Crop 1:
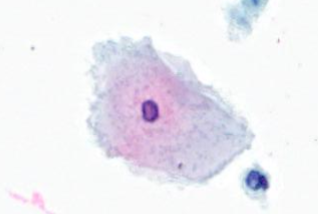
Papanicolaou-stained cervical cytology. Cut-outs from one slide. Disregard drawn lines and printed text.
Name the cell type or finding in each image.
Read as superficial squamous cell(s).
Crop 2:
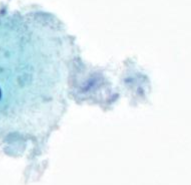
Seen here: Trichomonas vaginalis (category: organism).
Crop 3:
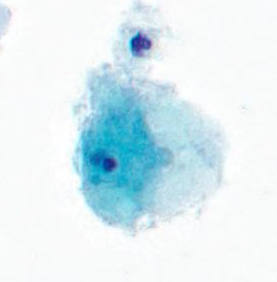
This shows Trichomonas vaginalis.
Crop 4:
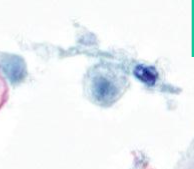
Interpretation: Trichomonas vaginalis.
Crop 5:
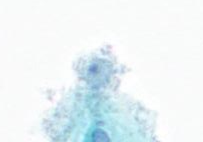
Seen here: Trichomonas vaginalis (category: organism).